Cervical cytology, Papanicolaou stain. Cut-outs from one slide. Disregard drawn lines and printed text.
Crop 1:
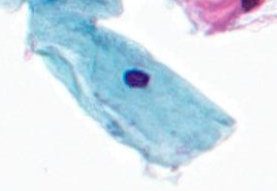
Interpretation: superficial squamous cell(s).
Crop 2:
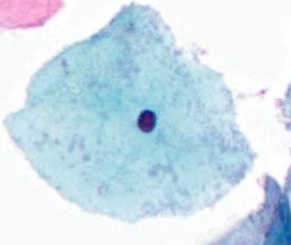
Read as superficial squamous cell(s).
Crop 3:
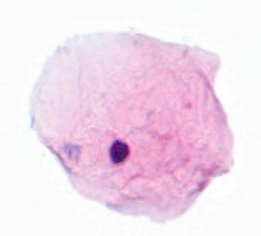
The finding here is superficial squamous cell(s).
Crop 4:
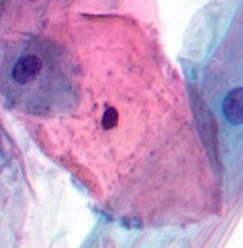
Interpretation: superficial squamous cell(s).